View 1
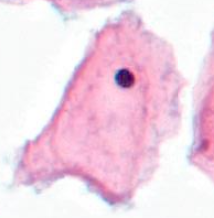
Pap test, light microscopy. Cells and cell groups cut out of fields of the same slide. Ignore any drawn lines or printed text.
{"finding": "superficial squamous cell(s)", "category": "normal cellular component"}
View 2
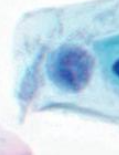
{"finding": "Trichomonas vaginalis", "category": "organism"}
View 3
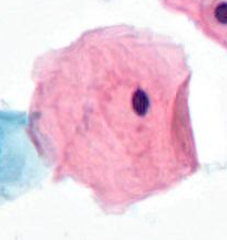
{"finding": "superficial squamous cell(s)", "category": "normal cellular component"}
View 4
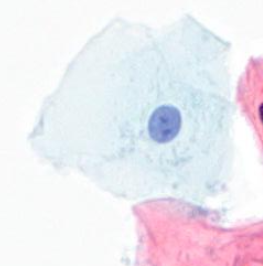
{"finding": "intermediate squamous cell(s)", "category": "normal cellular component"}